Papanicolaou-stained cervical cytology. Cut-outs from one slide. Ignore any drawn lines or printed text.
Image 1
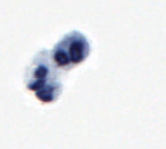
Interpretation: polymorphonuclear neutrophil(s).
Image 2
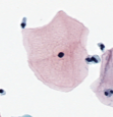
The finding here is superficial squamous cell(s).
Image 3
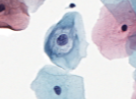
Interpretation: LSIL.